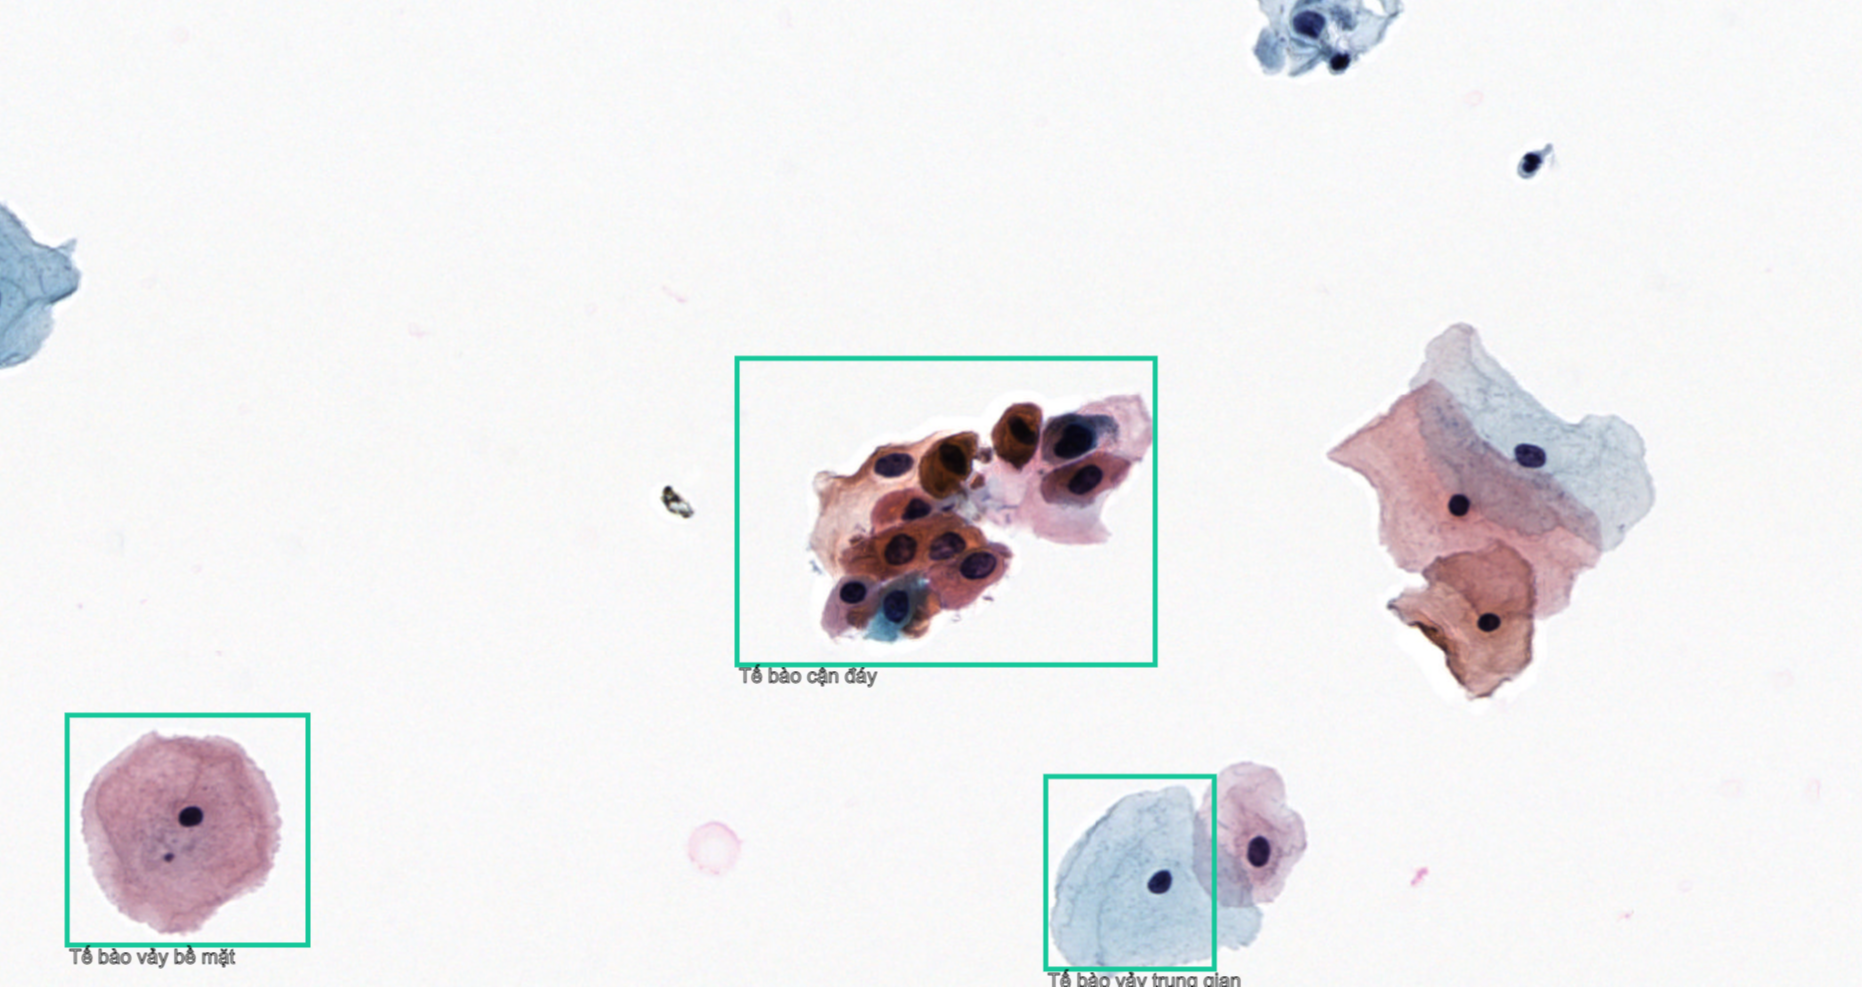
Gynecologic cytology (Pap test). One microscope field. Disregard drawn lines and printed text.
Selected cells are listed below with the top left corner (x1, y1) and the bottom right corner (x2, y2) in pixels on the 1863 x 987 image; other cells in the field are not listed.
- x1=31, y1=693, x2=341, y2=972: superficial squamous cell(s)
- x1=68, y1=716, x2=309, y2=946: superficial squamous cell(s)
- x1=713, y1=306, x2=1190, y2=705: LSIL
- x1=1029, y1=783, x2=1253, y2=986: intermediate squamous cell(s)
- x1=1046, y1=777, x2=1215, y2=970: intermediate squamous cell(s)
- x1=1303, y1=424, x2=1617, y2=738: superficial squamous cell(s)